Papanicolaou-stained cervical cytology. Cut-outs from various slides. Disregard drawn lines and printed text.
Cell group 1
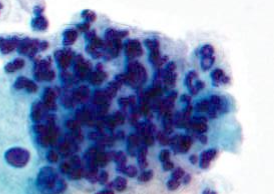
{"finding": "neutrophil(s)"}
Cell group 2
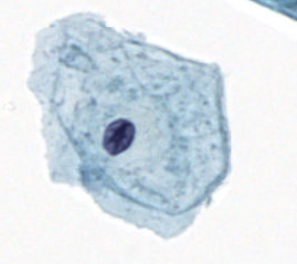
{"finding": "intermediate squamous cell(s)", "category": "normal cellular component"}